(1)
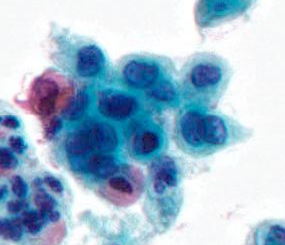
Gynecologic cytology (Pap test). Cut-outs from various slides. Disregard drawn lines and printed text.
Read as squamous cell carcinoma (SCC).
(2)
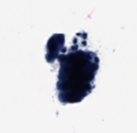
Endometrial cells.
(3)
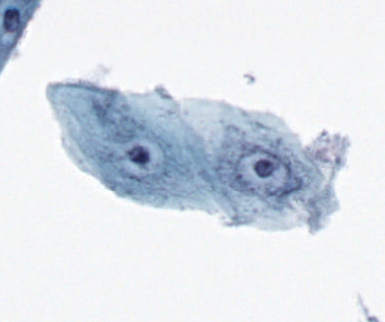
Squamous cell(s) with a perinuclear halo.